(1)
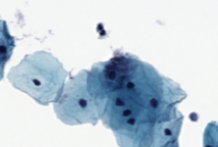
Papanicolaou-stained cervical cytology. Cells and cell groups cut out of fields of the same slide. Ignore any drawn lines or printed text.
Intermediate squamous cell(s).
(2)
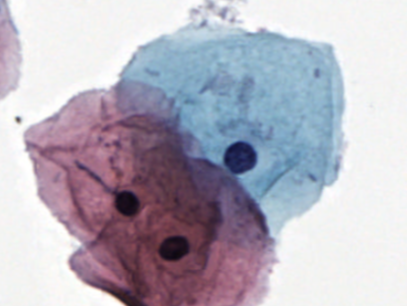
Seen here: superficial squamous cell(s) (category: normal cellular component).
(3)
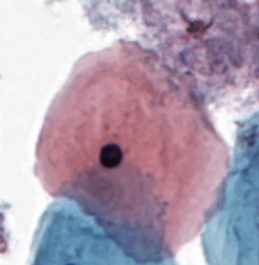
Seen here: superficial squamous cell(s) (category: normal cellular component).
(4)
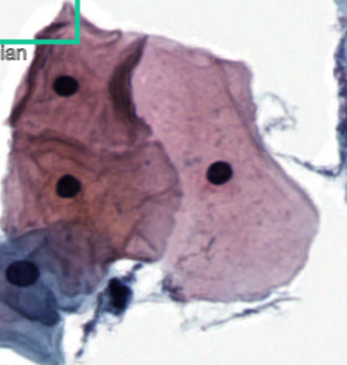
Superficial squamous cell(s). Category: normal cellular component.
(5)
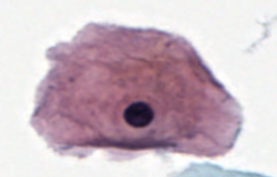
Superficial squamous cell(s). Category: normal cellular component.
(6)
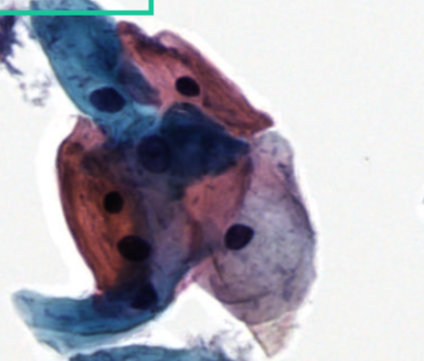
Read as superficial squamous cell(s).